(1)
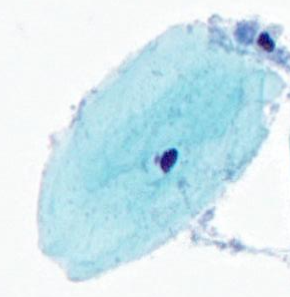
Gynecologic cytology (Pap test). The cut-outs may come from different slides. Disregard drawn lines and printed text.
The finding here is superficial squamous cell(s).
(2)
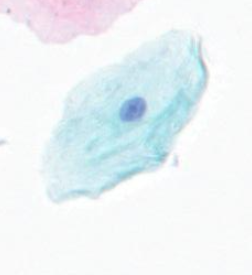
Intermediate squamous cell(s). Category: normal cellular component.
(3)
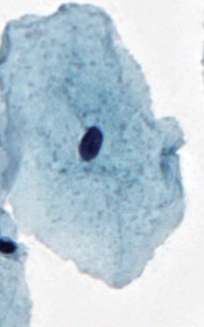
This shows superficial squamous cell(s).